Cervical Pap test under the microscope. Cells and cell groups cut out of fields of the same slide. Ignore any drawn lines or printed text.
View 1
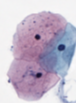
The finding here is superficial squamous cell(s).
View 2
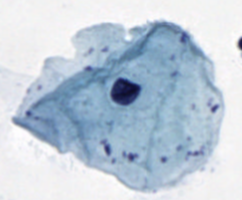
The finding here is intermediate squamous cell(s).
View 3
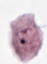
The finding here is superficial squamous cell(s).
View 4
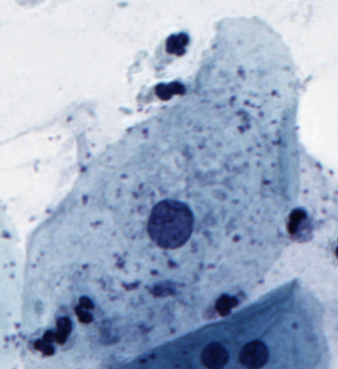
Atypical squamous cells of undetermined significance (ASC-US).
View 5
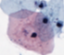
The finding here is superficial squamous cell(s).
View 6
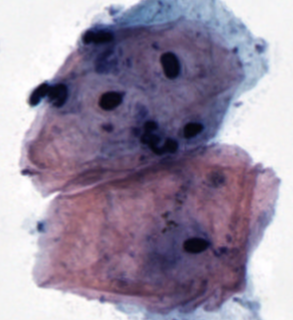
Read as superficial squamous cell(s).
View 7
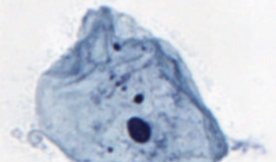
This shows superficial squamous cell(s).
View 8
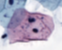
The finding here is superficial squamous cell(s).